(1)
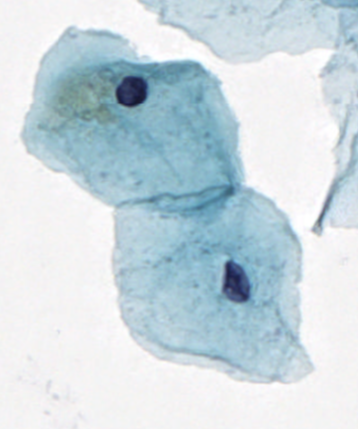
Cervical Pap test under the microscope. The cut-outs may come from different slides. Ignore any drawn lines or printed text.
Intermediate squamous cell(s). Category: normal cellular component.
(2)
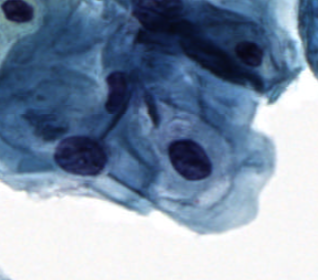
Atypical squamous cells of undetermined significance (ASC-US).